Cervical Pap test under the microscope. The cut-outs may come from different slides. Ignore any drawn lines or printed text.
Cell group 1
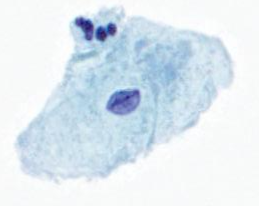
{"finding": "intermediate squamous cell(s)", "category": "normal cellular component"}
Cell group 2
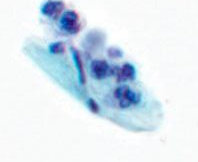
{"finding": "neutrophil(s)"}
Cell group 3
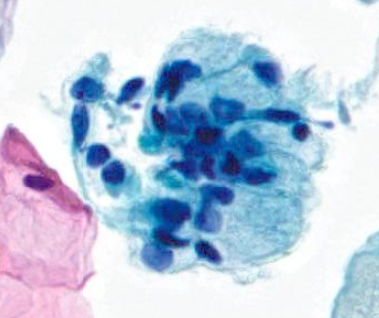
{"finding": "endocervical cell(s)", "category": "normal cellular component"}